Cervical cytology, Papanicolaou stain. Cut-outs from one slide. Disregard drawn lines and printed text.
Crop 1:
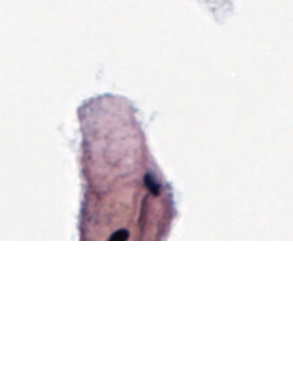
Read as superficial squamous cell(s).
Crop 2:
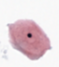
Read as superficial squamous cell(s).
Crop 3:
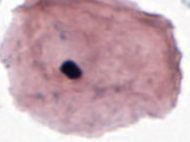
Seen here: superficial squamous cell(s) (category: normal cellular component).